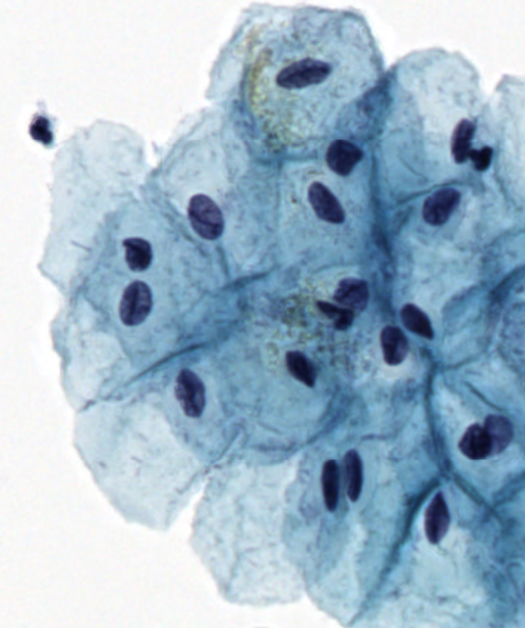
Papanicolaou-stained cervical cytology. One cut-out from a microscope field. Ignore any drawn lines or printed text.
Seen here: intermediate squamous cell(s) (category: normal cellular component).